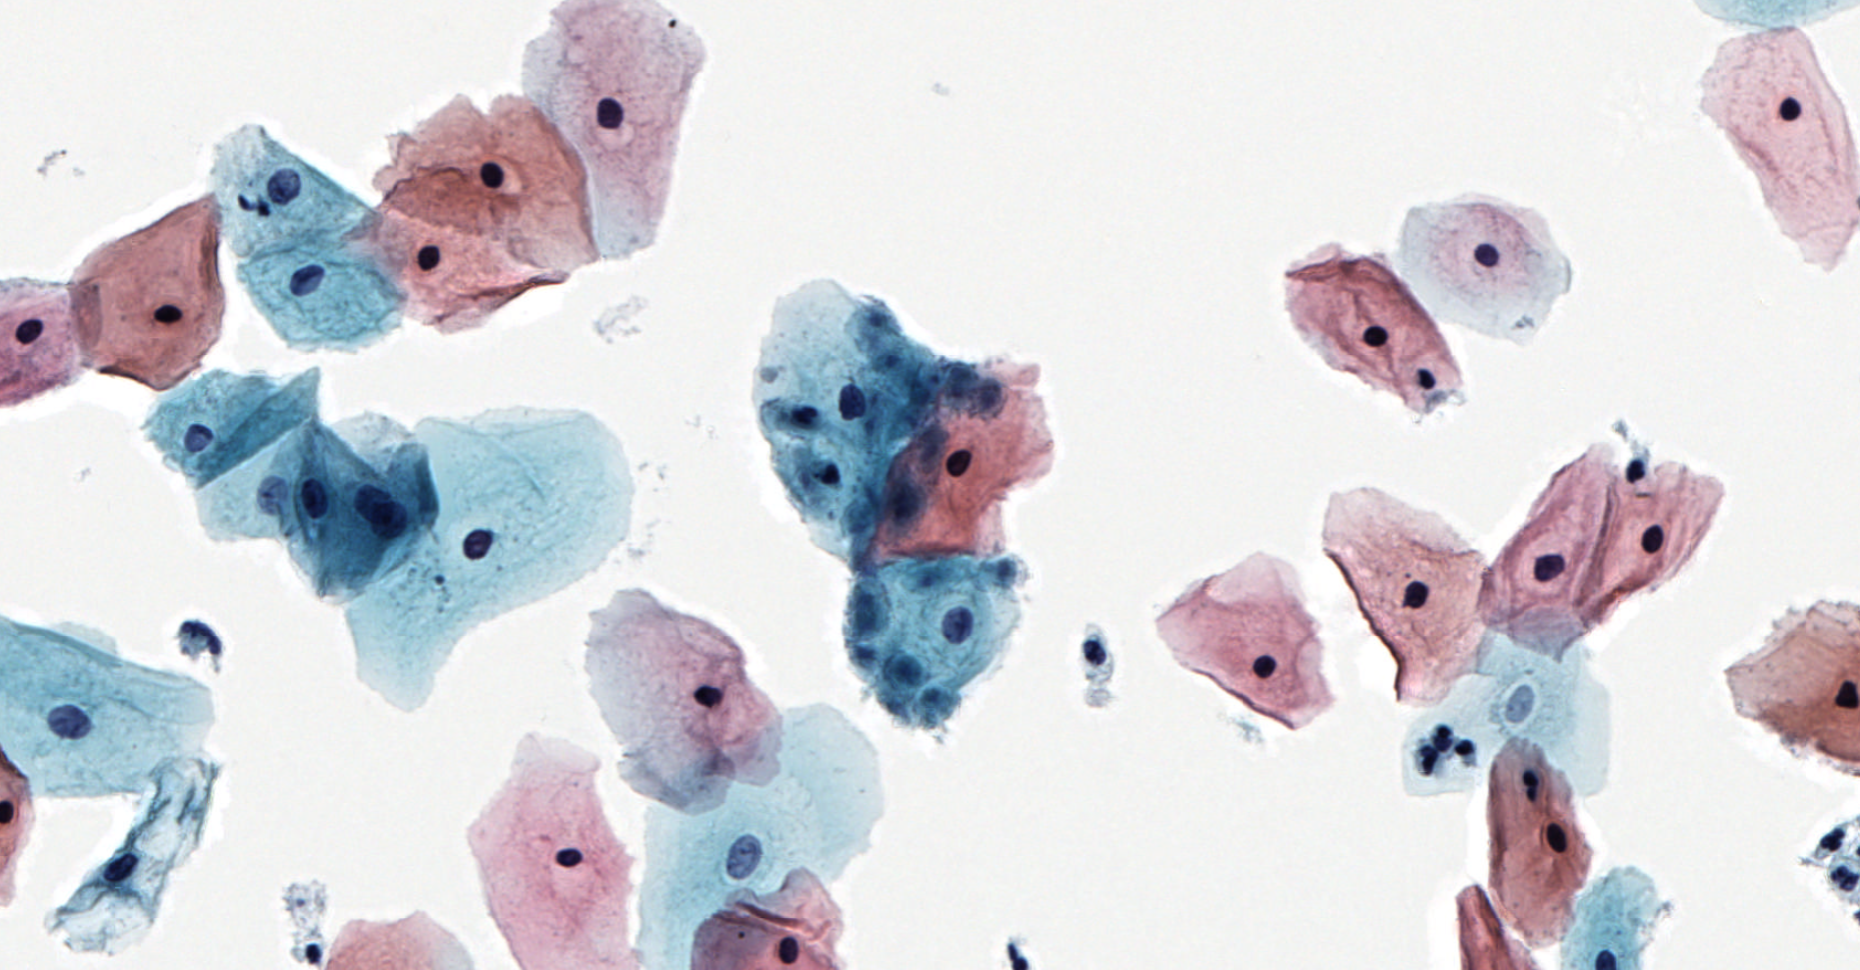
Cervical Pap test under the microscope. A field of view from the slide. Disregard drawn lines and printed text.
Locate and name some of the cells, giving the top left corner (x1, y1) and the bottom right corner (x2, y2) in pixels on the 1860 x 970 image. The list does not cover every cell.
- x1=0, y1=559, x2=267, y2=798: intermediate squamous cell(s)
- x1=183, y1=97, x2=425, y2=289: intermediate squamous cell(s)
- x1=308, y1=371, x2=629, y2=726: intermediate squamous cell(s)
- x1=427, y1=717, x2=649, y2=970: superficial squamous cell(s)
- x1=545, y1=570, x2=814, y2=816: superficial squamous cell(s)
- x1=1129, y1=549, x2=1373, y2=764: superficial squamous cell(s)
- x1=1387, y1=172, x2=1597, y2=348: superficial squamous cell(s)
- x1=1437, y1=735, x2=1674, y2=955: superficial squamous cell(s)
- x1=1452, y1=430, x2=1799, y2=658: superficial squamous cell(s)
- x1=1686, y1=0, x2=1860, y2=312: superficial squamous cell(s)